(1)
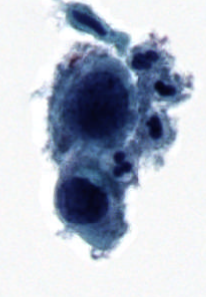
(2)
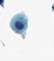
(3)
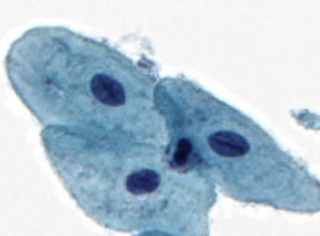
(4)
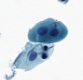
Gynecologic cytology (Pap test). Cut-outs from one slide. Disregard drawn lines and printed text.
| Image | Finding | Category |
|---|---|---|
| 1 | HSIL | epithelial cell abnormality, squamous |
| 2 | parabasal cell(s) | normal cellular component |
| 3 | intermediate squamous cell(s) | normal cellular component |
| 4 | parabasal cell(s) | normal cellular component |